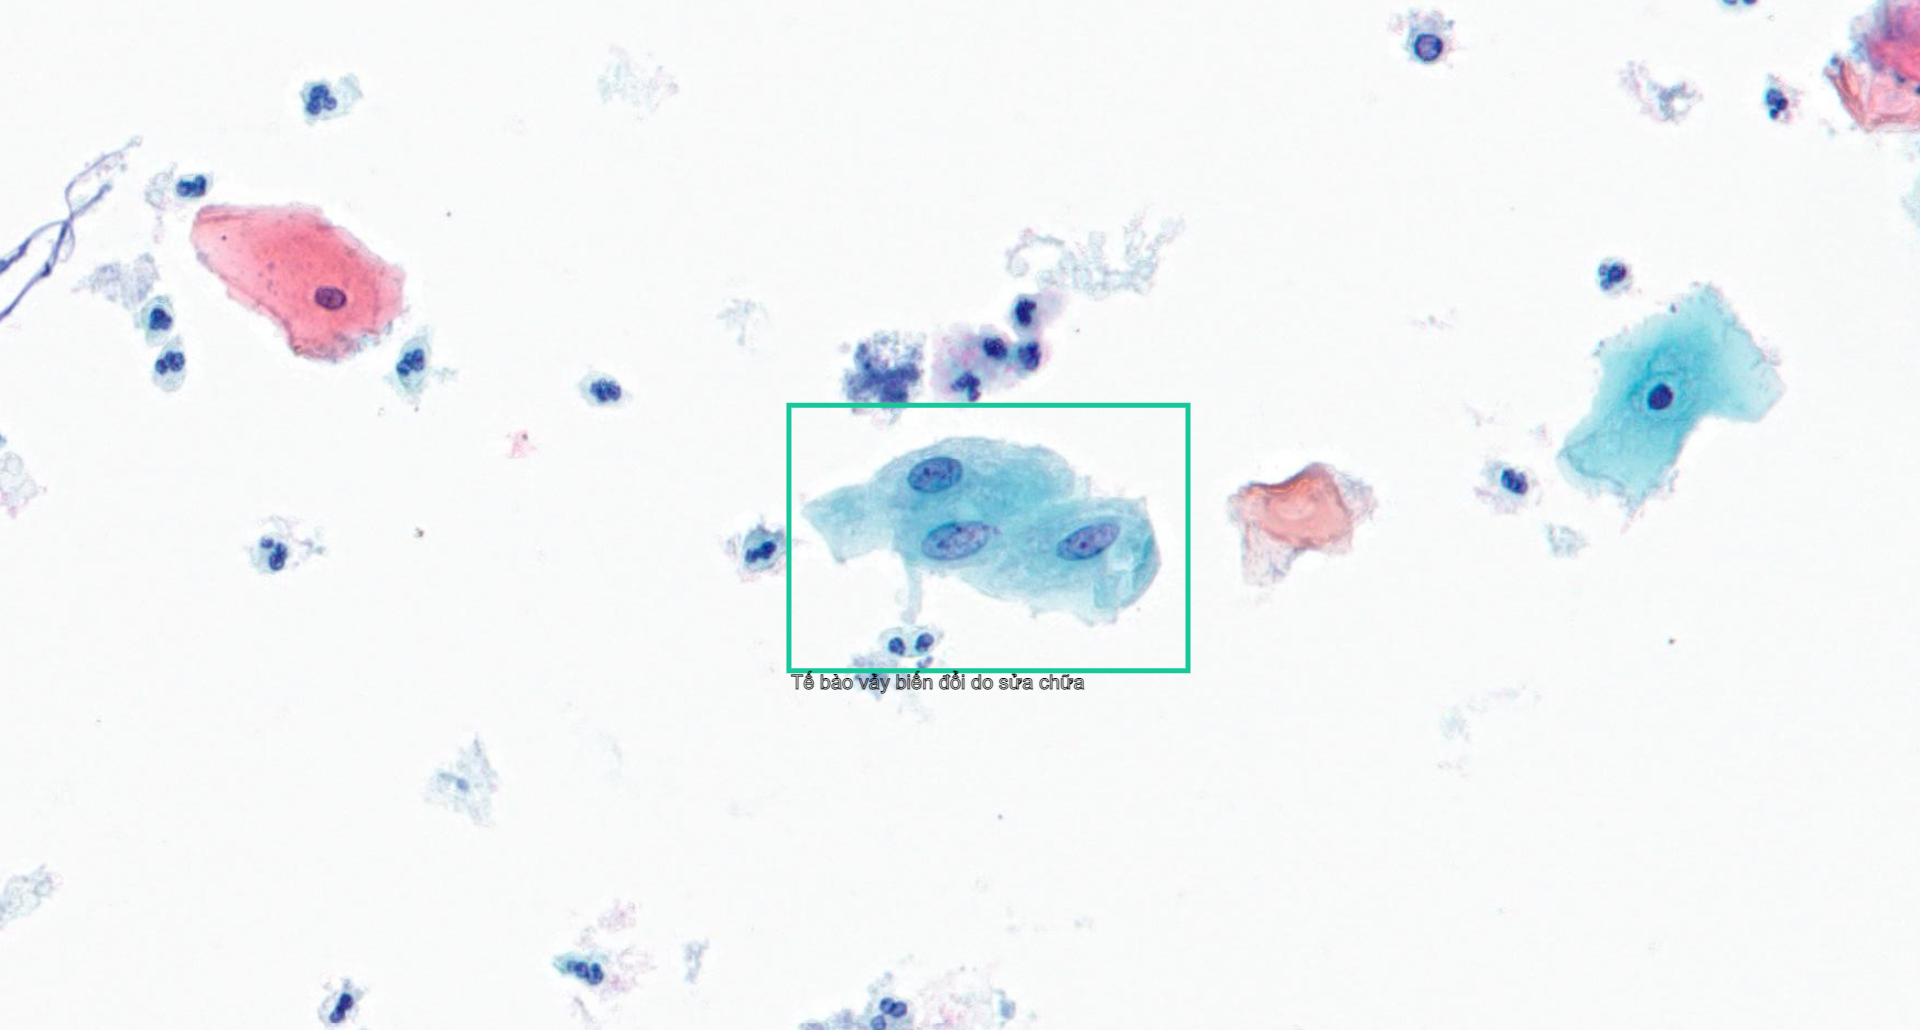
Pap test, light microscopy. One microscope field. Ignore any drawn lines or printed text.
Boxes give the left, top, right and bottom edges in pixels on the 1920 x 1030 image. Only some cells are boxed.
Squamous metaplasia at left=789, top=405, right=1188, bottom=671